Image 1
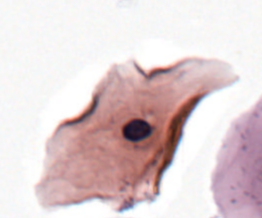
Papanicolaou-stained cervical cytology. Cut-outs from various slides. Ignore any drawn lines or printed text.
Finding: superficial squamous cell(s)
Category: normal cellular component
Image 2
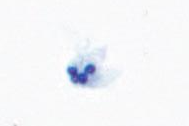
Finding: polymorphonuclear neutrophil(s)
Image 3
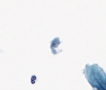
Finding: Trichomonas vaginalis
Category: organism
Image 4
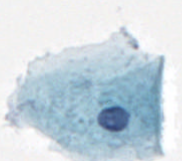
Finding: intermediate squamous cell(s)
Category: normal cellular component
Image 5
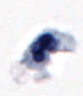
Finding: polymorphonuclear neutrophil(s)